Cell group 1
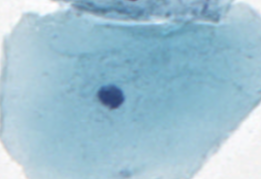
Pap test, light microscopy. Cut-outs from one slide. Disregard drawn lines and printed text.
The finding here is superficial squamous cell(s).
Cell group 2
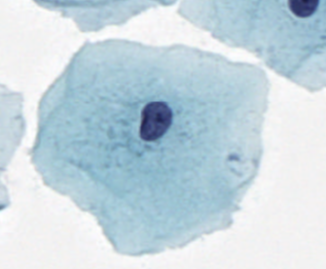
The finding here is intermediate squamous cell(s).
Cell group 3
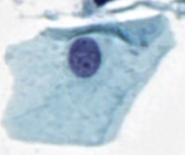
The finding here is intermediate squamous cell(s).
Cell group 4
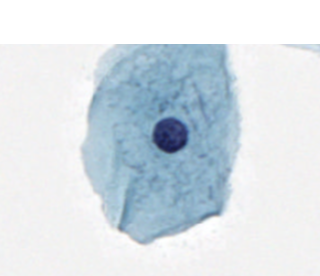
Intermediate squamous cell(s). Category: normal cellular component.
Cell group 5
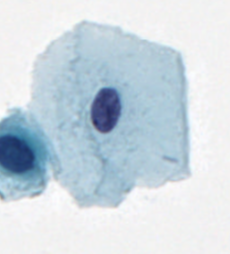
Intermediate squamous cell(s). Category: normal cellular component.
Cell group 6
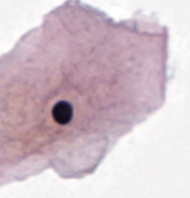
Superficial squamous cell(s).
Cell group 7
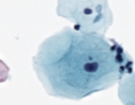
This shows intermediate squamous cell(s).
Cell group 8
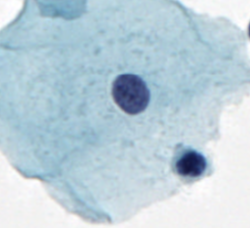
Intermediate squamous cell(s). Category: normal cellular component.